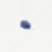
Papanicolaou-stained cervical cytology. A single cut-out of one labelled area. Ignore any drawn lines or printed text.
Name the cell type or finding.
Read as Trichomonas vaginalis.